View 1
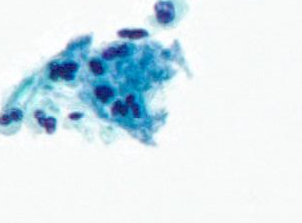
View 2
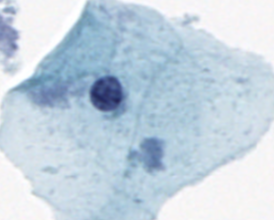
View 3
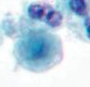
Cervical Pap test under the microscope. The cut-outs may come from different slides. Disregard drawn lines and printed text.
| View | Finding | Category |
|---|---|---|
| 1 | neutrophil(s) | - |
| 2 | intermediate squamous cell(s) | normal cellular component |
| 3 | Trichomonas vaginalis | organism |